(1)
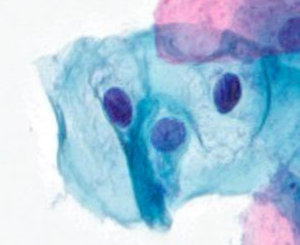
Gynecologic cytology (Pap test).
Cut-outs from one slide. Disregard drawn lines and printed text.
This shows intermediate squamous cell(s).
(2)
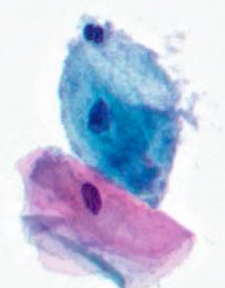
Interpretation: superficial squamous cell(s).
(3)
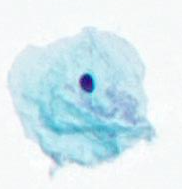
This shows superficial squamous cell(s).